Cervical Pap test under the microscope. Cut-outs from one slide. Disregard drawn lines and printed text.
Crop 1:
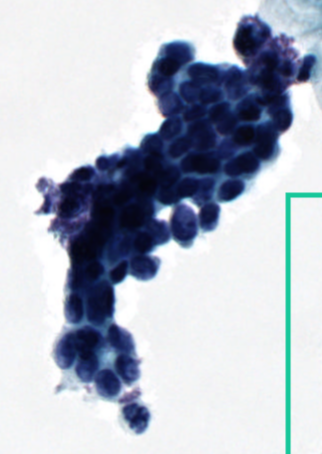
Read as endometrial cells.
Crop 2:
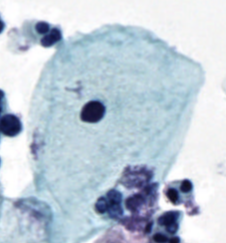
Superficial squamous cell(s).
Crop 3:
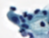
Interpretation: squamous metaplasia.